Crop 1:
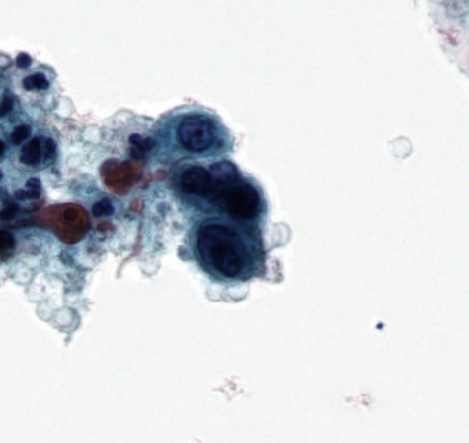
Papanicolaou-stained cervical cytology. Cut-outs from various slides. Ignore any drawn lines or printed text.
Finding: HSIL
Category: epithelial cell abnormality, squamous
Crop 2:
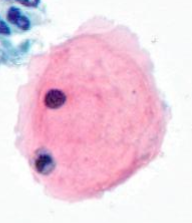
Finding: superficial squamous cell(s)
Category: normal cellular component
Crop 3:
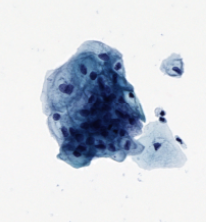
Finding: intermediate squamous cell(s)
Category: normal cellular component
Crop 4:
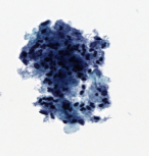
Finding: polymorphonuclear neutrophil(s)